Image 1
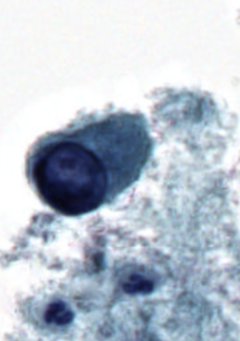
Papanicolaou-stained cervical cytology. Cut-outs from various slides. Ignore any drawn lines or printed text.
Atypical endocervical cells, NOS. Category: epithelial cell abnormality, glandular.
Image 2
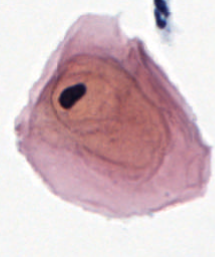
This shows superficial squamous cell(s).
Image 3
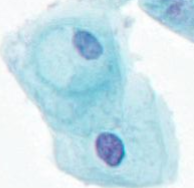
This shows intermediate squamous cell(s).
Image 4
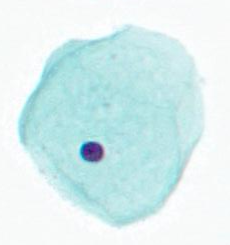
Superficial squamous cell(s). Category: normal cellular component.
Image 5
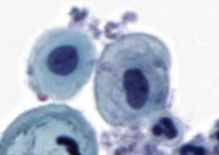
Interpretation: parabasal cell(s).